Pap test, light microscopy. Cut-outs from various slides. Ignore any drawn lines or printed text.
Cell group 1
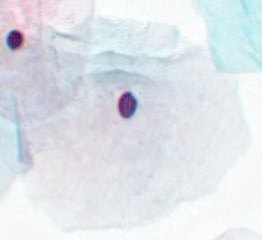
Finding: superficial squamous cell(s)
Category: normal cellular component
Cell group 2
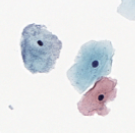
Finding: superficial squamous cell(s)
Category: normal cellular component
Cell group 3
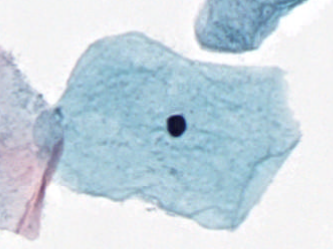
Finding: superficial squamous cell(s)
Category: normal cellular component
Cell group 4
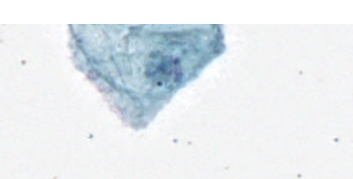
Finding: intermediate squamous cell(s)
Category: normal cellular component
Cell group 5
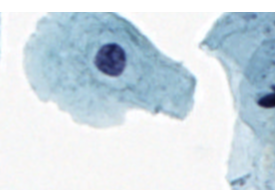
Finding: intermediate squamous cell(s)
Category: normal cellular component